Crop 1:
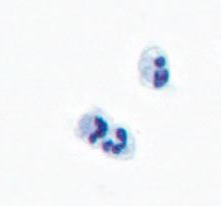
Gynecologic cytology (Pap test).
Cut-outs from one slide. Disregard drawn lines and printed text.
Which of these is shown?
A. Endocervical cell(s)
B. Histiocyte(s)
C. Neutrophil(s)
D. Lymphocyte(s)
C. Neutrophil(s)
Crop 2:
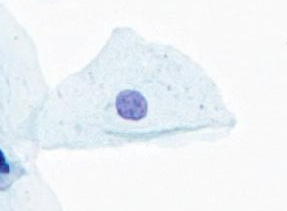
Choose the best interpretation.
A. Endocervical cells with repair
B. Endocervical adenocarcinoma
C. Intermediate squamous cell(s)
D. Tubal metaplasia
C. Intermediate squamous cell(s)
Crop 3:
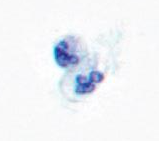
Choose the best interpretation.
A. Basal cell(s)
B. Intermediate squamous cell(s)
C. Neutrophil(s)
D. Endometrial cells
C. Neutrophil(s)